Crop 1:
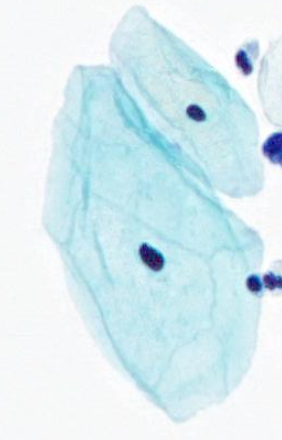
Cervical cytology, Papanicolaou stain.
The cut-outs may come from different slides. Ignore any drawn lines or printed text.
{"finding": "superficial squamous cell(s)", "category": "normal cellular component"}
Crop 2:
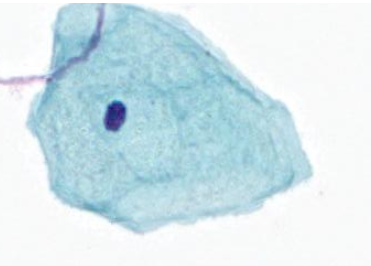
{"finding": "superficial squamous cell(s)", "category": "normal cellular component"}
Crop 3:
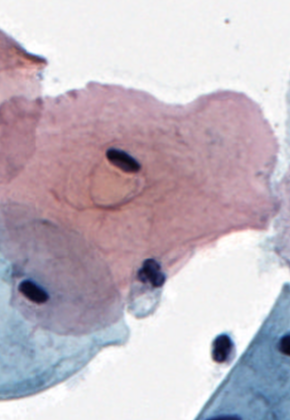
{"finding": "superficial squamous cell(s)", "category": "normal cellular component"}
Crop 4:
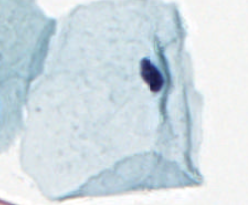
{"finding": "intermediate squamous cell(s)", "category": "normal cellular component"}
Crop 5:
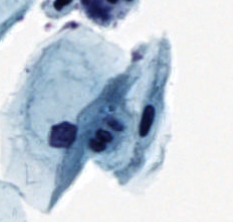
{"finding": "intermediate squamous cell(s)", "category": "normal cellular component"}